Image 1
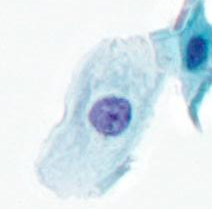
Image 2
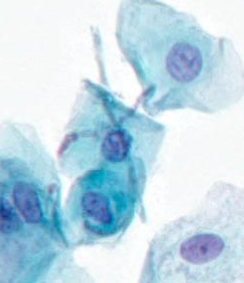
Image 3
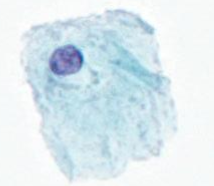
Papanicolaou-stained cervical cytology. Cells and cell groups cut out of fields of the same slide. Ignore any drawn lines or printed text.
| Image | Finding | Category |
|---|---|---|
| 1 | squamous cell(s) with a perinuclear halo | - |
| 2 | Candida spp. | organism |
| 3 | intermediate squamous cell(s) | normal cellular component |